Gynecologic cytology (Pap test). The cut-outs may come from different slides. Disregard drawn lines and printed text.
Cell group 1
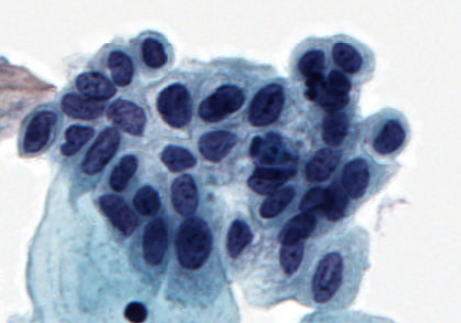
The finding here is high-grade squamous intraepithelial lesion (HSIL).
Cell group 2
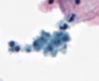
The finding here is Trichomonas vaginalis.
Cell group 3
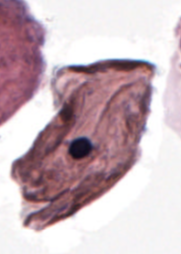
This shows superficial squamous cell(s).
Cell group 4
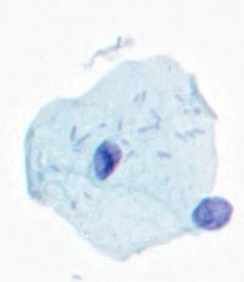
The finding here is intermediate squamous cell(s).
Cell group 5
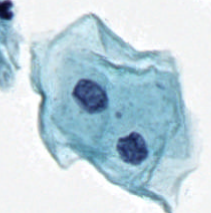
Intermediate squamous cell(s). Category: normal cellular component.